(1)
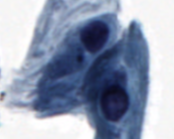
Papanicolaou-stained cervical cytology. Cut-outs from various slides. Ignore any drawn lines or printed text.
Squamous metaplasia. Category: non-neoplastic finding.
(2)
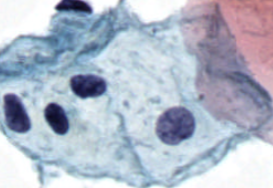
Interpretation: intermediate squamous cell(s).
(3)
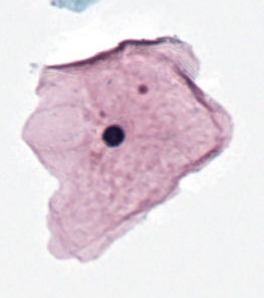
Superficial squamous cell(s).
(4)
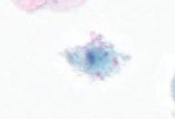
Trichomonas vaginalis.
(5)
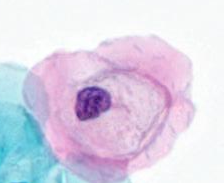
The finding here is ASC-US.